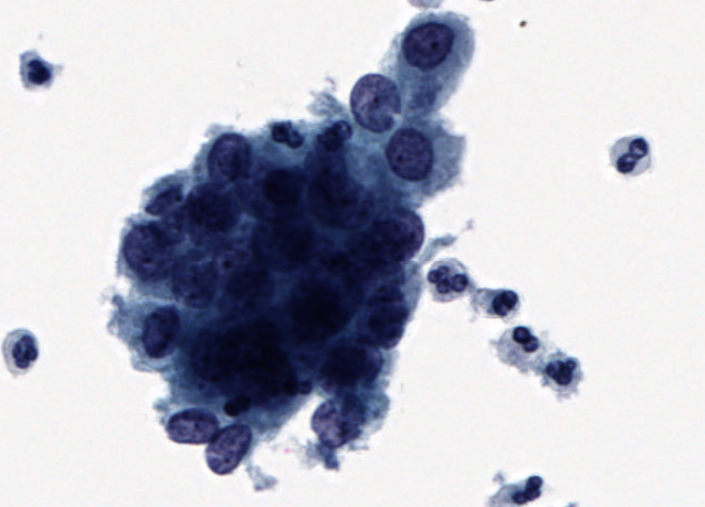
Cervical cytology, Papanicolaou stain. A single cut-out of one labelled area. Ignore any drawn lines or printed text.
Finding: ASC-H
Category: epithelial cell abnormality, squamous